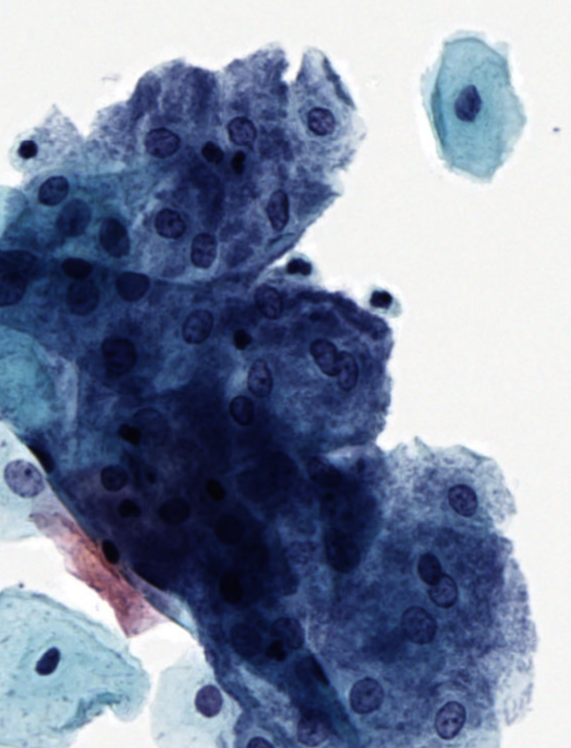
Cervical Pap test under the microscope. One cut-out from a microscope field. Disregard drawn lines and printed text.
{"finding": "Gardnerella vaginalis", "category": "organism"}